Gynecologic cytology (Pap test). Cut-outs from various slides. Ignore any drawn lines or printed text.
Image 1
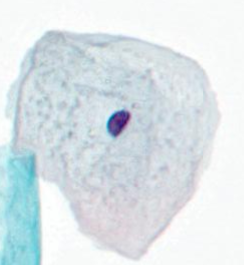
The finding here is superficial squamous cell(s).
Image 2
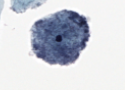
Seen here: Gardnerella vaginalis (category: organism).
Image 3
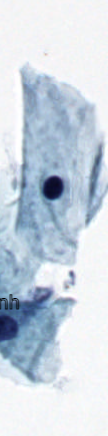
Interpretation: intermediate squamous cell(s).
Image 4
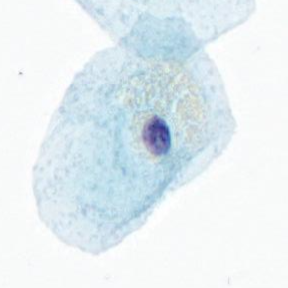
The finding here is intermediate squamous cell(s).
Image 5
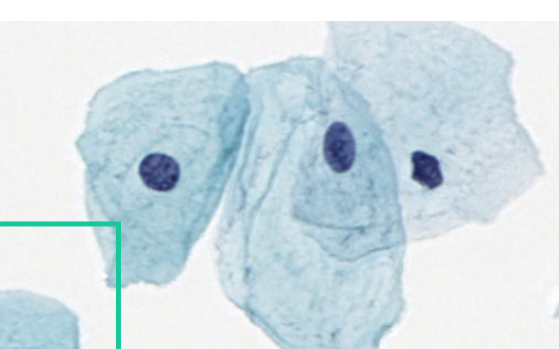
Intermediate squamous cell(s).
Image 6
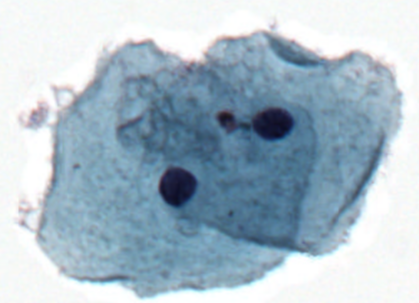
Read as superficial squamous cell(s).